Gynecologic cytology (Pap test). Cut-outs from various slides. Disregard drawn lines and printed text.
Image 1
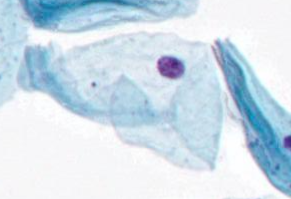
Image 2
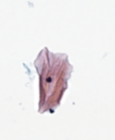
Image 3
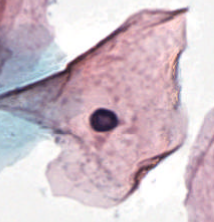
Image 1: superficial squamous cell(s)
Image 2: superficial squamous cell(s)
Image 3: superficial squamous cell(s)